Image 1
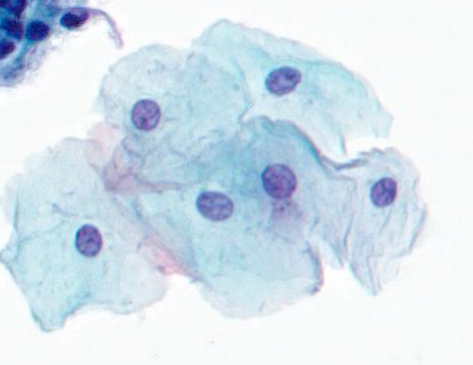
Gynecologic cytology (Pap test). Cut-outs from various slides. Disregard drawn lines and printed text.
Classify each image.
Read as intermediate squamous cell(s).
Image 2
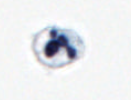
Neutrophil(s).
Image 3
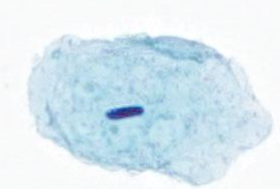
Read as superficial squamous cell(s).
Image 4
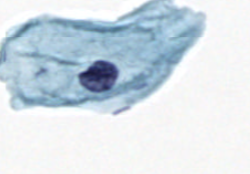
Read as atypical squamous cells of undetermined significance (ASC-US).
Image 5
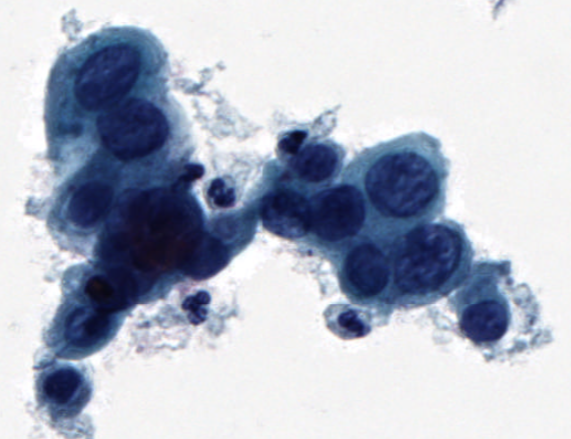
Atypical squamous cells, cannot exclude HSIL (ASC-H). Category: epithelial cell abnormality, squamous.